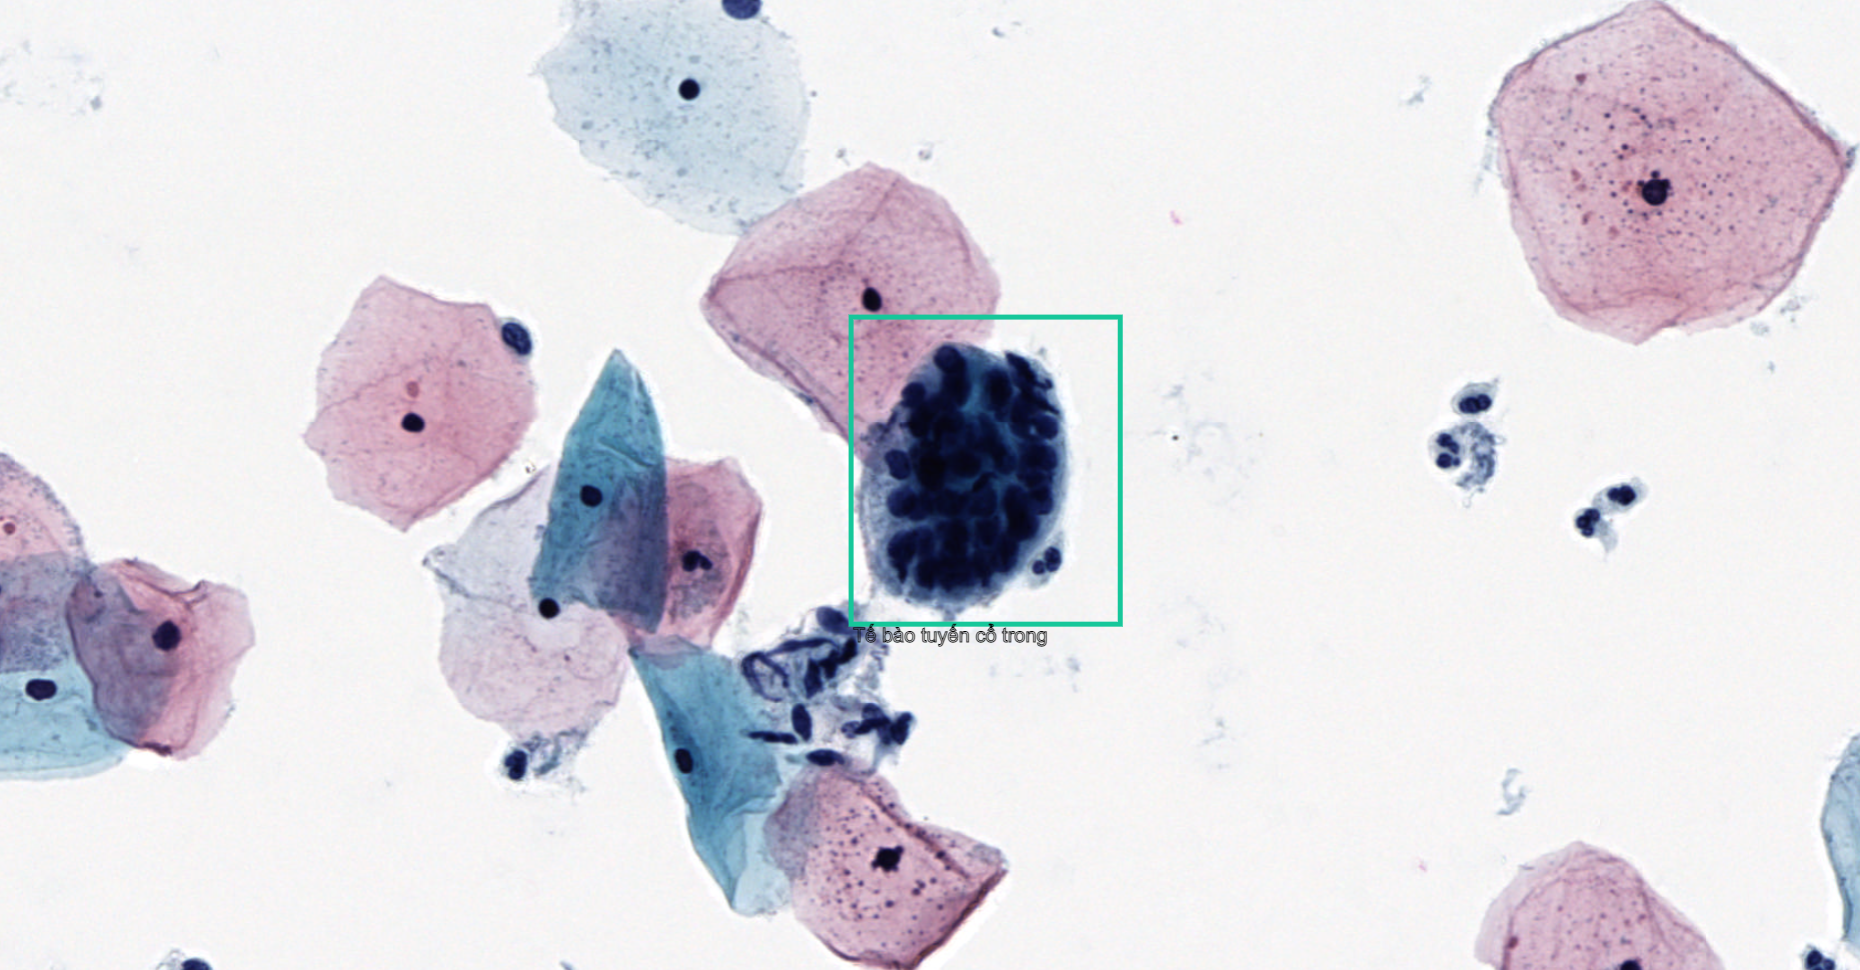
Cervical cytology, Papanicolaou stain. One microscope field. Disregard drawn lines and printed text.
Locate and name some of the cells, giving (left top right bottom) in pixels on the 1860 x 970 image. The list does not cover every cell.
1. Neutrophil(s): (459 727 601 812)
2. Endocervical cell(s): (723 608 983 779)
3. Endocervical cell(s): (851 317 1120 624)
4. Neutrophil(s): (1003 523 1097 615)
5. Neutrophil(s): (1381 342 1525 523)
6. Superficial squamous cell(s): (1421 0 1860 362)
7. Neutrophil(s): (1523 434 1718 606)